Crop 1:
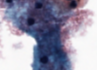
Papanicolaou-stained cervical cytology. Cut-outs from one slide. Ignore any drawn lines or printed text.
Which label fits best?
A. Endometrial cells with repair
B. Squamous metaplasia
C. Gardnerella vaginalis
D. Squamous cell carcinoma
C. Gardnerella vaginalis
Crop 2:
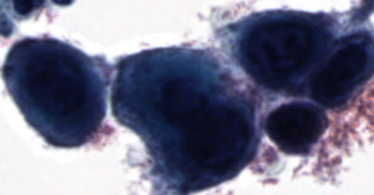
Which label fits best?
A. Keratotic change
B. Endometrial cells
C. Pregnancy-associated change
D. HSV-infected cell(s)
D. HSV-infected cell(s)